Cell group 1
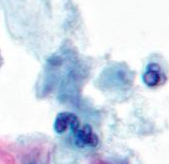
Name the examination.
Pap test, light microscopy.
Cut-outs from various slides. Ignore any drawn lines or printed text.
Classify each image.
Trichomonas vaginalis.
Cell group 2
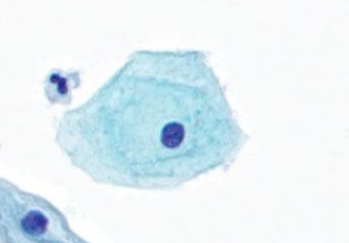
Read as intermediate squamous cell(s).
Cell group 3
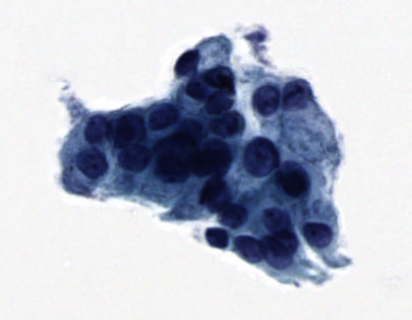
Interpretation: endocervical glandular cell(s).
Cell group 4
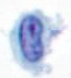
Read as histiocyte(s).
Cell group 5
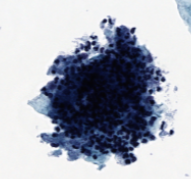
Polymorphonuclear neutrophil(s).
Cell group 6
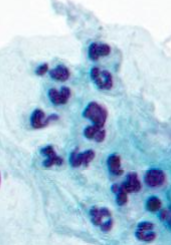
This shows polymorphonuclear neutrophil(s).
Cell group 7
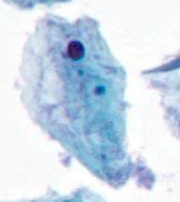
Gardnerella vaginalis. Category: organism.
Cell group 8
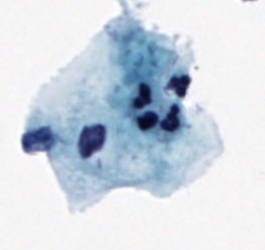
Intermediate squamous cell(s).